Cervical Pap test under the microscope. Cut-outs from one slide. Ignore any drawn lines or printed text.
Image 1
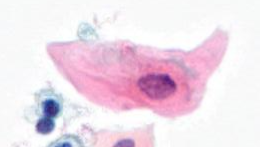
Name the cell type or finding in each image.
Read as atypical squamous cells of undetermined significance (ASC-US).
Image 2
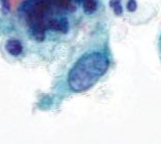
HSIL. Category: epithelial cell abnormality, squamous.
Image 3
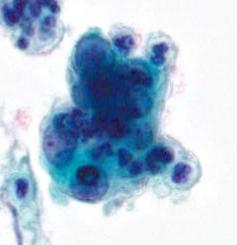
The finding here is squamous cell carcinoma.
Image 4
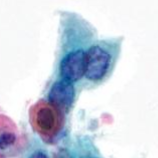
The finding here is squamous cell carcinoma.
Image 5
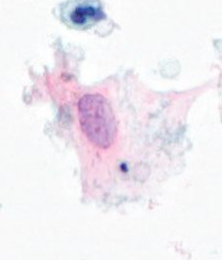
This shows squamous cell carcinoma.
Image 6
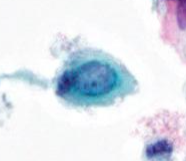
Seen here: atypical squamous cells, cannot exclude HSIL (ASC-H) (category: epithelial cell abnormality, squamous).